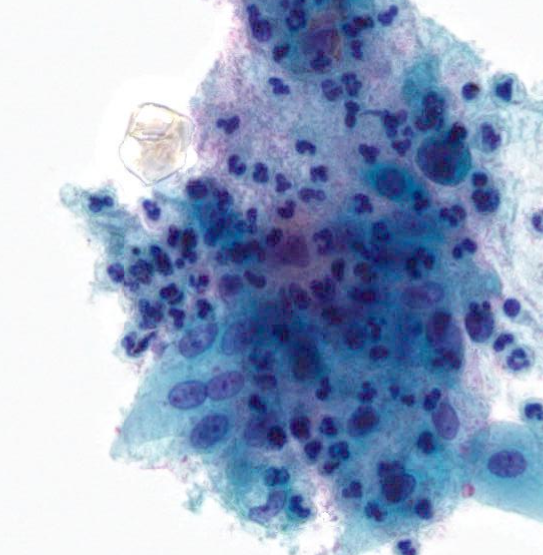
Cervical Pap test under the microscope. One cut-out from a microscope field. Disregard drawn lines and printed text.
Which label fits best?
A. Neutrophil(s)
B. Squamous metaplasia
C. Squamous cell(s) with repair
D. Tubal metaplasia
B. Squamous metaplasia